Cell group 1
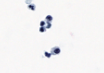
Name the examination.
Gynecologic cytology (Pap test).
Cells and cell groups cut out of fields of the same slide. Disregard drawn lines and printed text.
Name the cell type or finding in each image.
Neutrophil(s).
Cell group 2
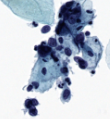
The finding here is atypical squamous cells, cannot exclude HSIL (ASC-H).
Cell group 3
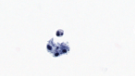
The finding here is neutrophil(s).
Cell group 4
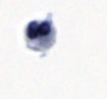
Interpretation: neutrophil(s).